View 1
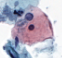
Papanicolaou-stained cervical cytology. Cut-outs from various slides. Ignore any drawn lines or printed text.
Finding: superficial squamous cell(s)
Category: normal cellular component
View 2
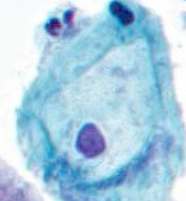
Finding: squamous cell(s) with a perinuclear halo
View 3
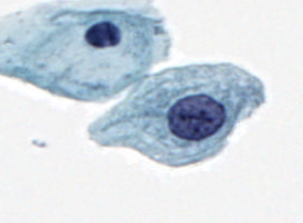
Finding: squamous metaplasia
Category: non-neoplastic finding